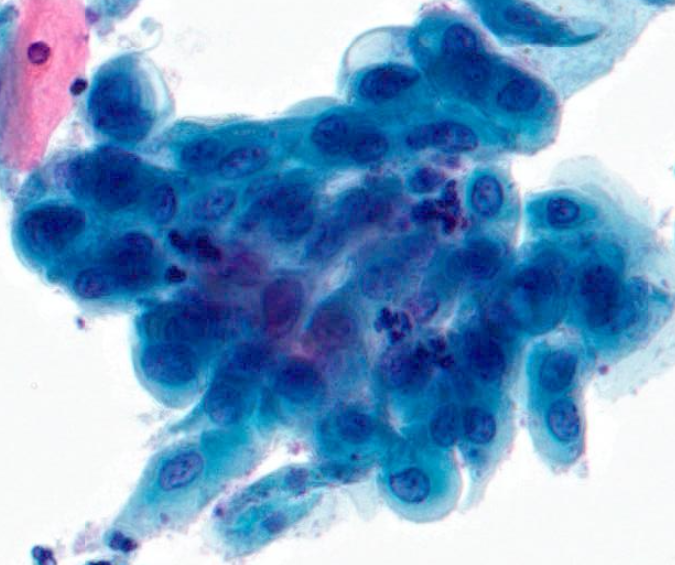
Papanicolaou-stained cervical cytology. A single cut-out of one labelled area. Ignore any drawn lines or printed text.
{"finding": "squamous metaplasia", "category": "non-neoplastic finding"}